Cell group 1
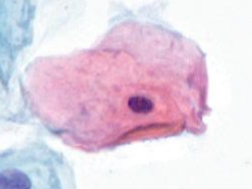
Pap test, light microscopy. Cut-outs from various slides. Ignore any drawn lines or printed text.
Finding: superficial squamous cell(s)
Category: normal cellular component
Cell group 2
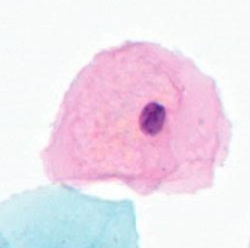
Finding: superficial squamous cell(s)
Category: normal cellular component
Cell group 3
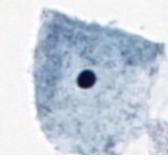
Finding: superficial squamous cell(s)
Category: normal cellular component
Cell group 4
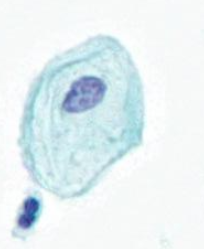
Finding: squamous metaplasia
Category: non-neoplastic finding
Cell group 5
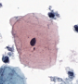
Finding: superficial squamous cell(s)
Category: normal cellular component